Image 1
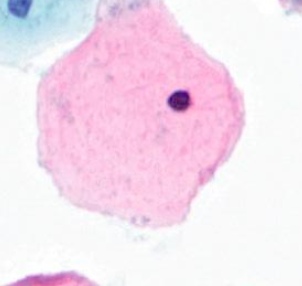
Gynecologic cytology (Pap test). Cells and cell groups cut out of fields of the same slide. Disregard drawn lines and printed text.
{"finding": "superficial squamous cell(s)", "category": "normal cellular component"}
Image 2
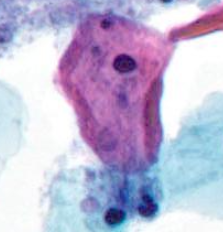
{"finding": "superficial squamous cell(s)", "category": "normal cellular component"}
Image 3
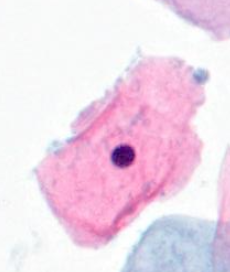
{"finding": "superficial squamous cell(s)", "category": "normal cellular component"}
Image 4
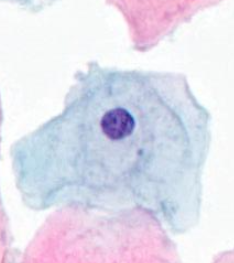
{"finding": "intermediate squamous cell(s)", "category": "normal cellular component"}
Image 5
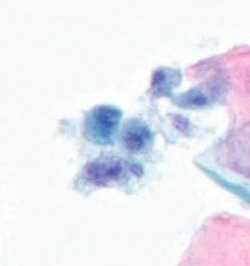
{"finding": "Trichomonas vaginalis", "category": "organism"}